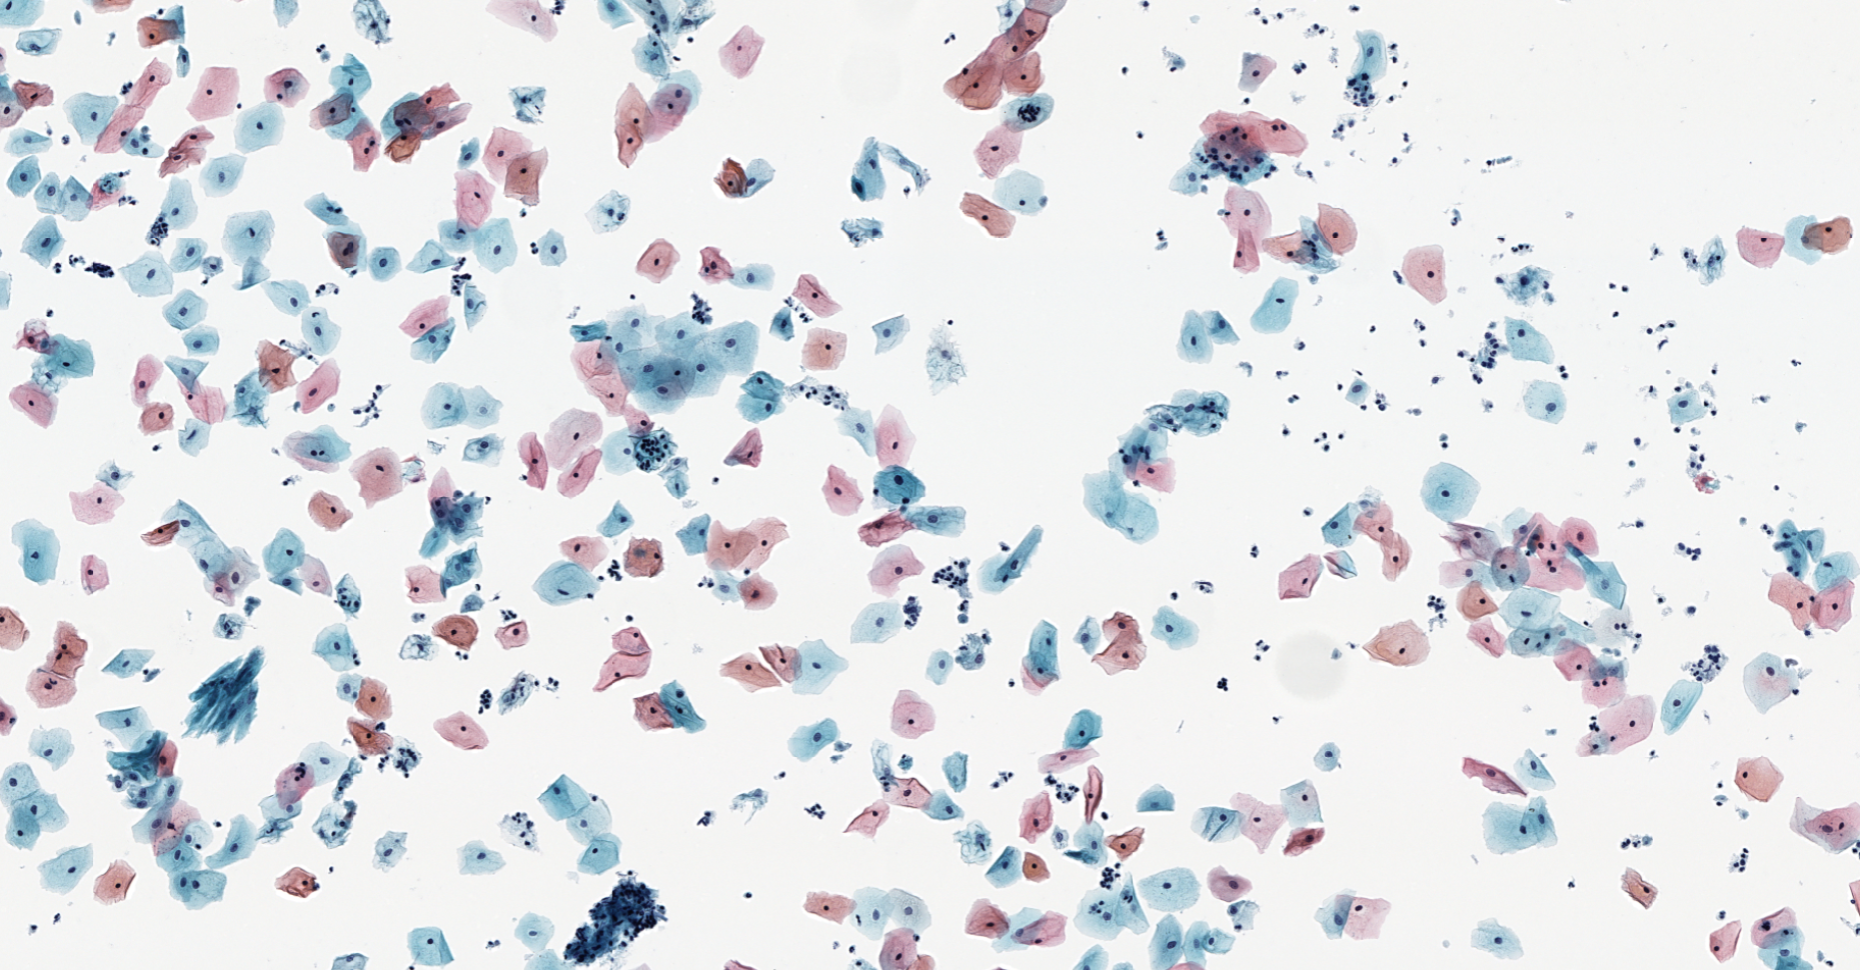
Cervical cytology, Papanicolaou stain.
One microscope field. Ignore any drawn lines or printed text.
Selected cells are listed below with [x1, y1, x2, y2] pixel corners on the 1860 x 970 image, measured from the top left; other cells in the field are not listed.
- [828, 421, 966, 556]: intermediate squamous cell(s)